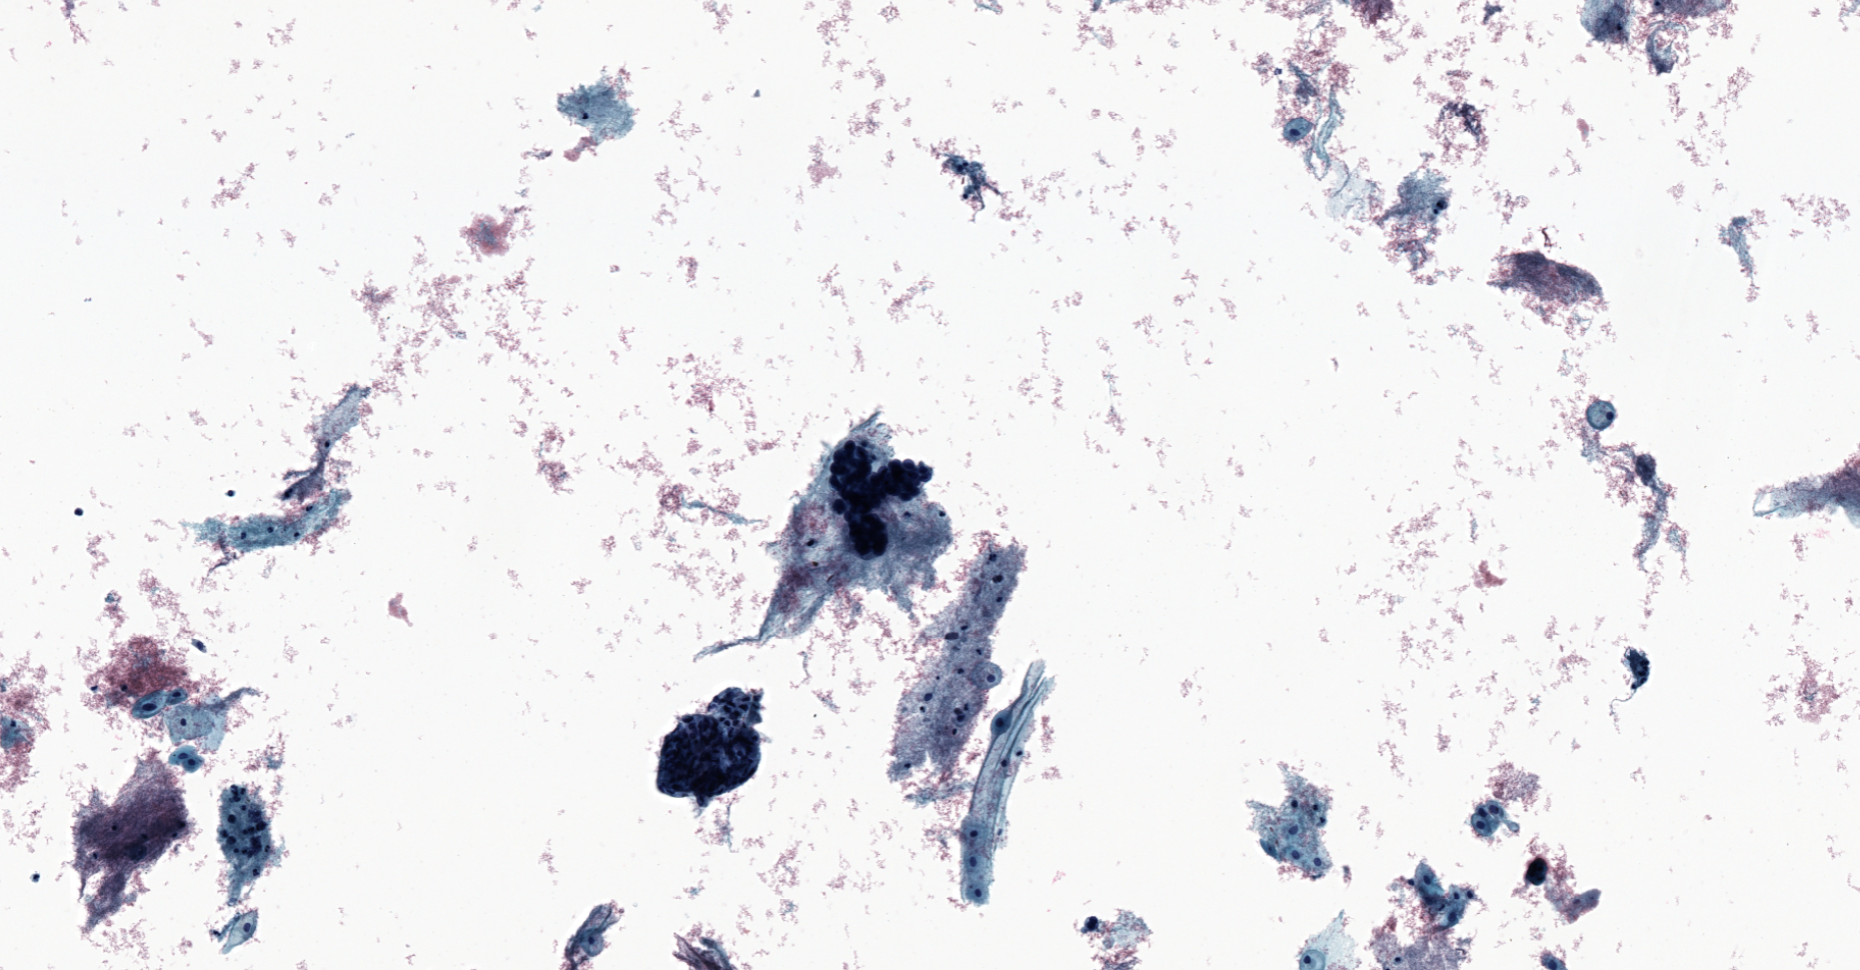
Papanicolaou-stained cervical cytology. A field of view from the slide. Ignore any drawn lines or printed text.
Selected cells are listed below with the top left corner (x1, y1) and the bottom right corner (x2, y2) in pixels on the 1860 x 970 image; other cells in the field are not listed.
Parabasal cell(s) at x1=118, y1=661, x2=219, y2=723
Squamous metaplasia at x1=160, y1=742, x2=216, y2=783
Squamous metaplasia at x1=1251, y1=759, x2=1351, y2=884
Squamous metaplasia at x1=1279, y1=103, x2=1329, y2=165
Squamous metaplasia at x1=1400, y1=867, x2=1489, y2=941
Parabasal cell(s) at x1=1445, y1=786, x2=1518, y2=855